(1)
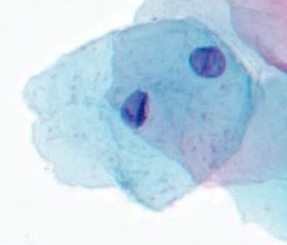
Papanicolaou-stained cervical cytology.
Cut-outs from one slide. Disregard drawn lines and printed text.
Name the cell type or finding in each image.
This shows intermediate squamous cell(s).
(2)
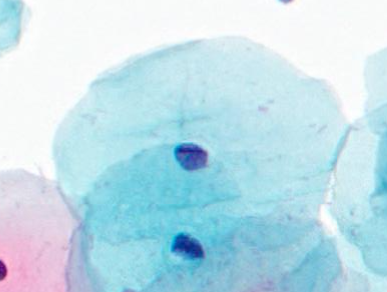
Intermediate squamous cell(s). Category: normal cellular component.
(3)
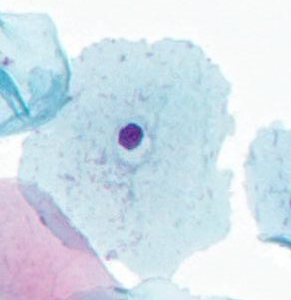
Superficial squamous cell(s). Category: normal cellular component.
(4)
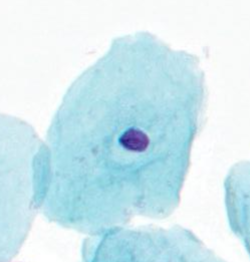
Intermediate squamous cell(s). Category: normal cellular component.
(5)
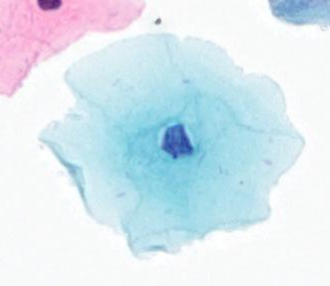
The finding here is intermediate squamous cell(s).